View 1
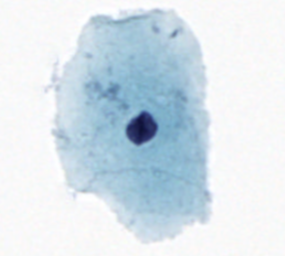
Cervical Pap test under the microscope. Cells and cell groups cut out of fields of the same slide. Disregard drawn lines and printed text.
Seen here: intermediate squamous cell(s) (category: normal cellular component).
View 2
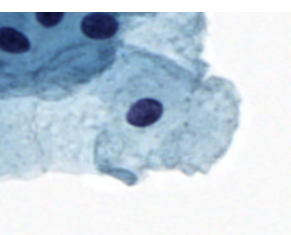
Read as intermediate squamous cell(s).